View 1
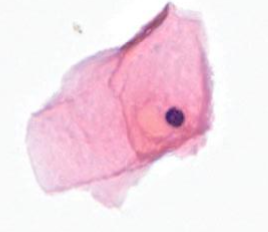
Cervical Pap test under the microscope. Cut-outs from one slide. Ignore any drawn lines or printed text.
Seen here: superficial squamous cell(s) (category: normal cellular component).
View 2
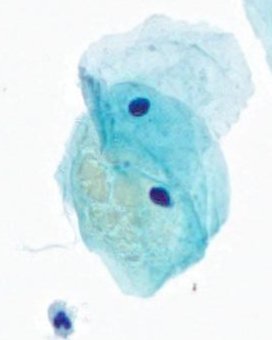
Interpretation: superficial squamous cell(s).
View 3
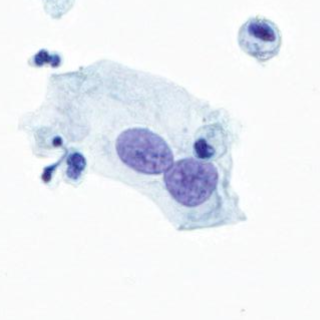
Seen here: LSIL (category: epithelial cell abnormality, squamous).
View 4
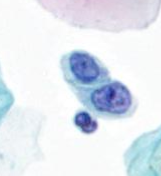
High-grade squamous intraepithelial lesion (HSIL).
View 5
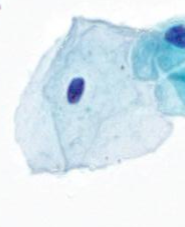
Superficial squamous cell(s). Category: normal cellular component.